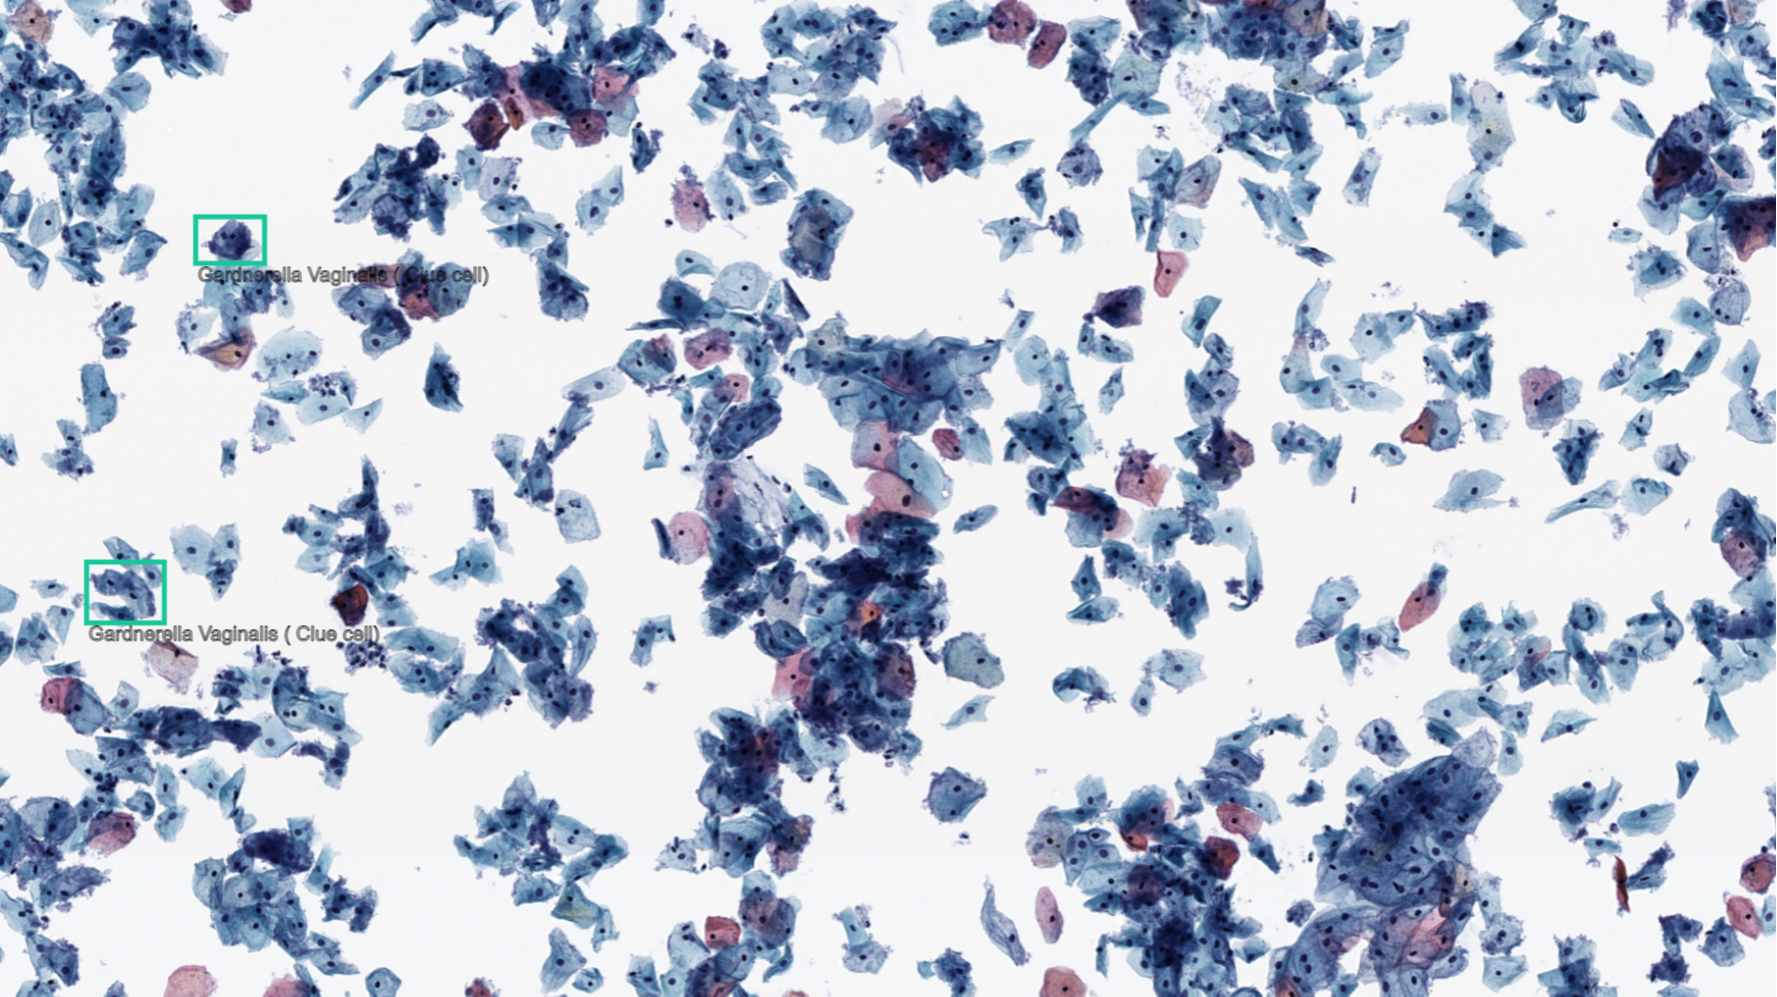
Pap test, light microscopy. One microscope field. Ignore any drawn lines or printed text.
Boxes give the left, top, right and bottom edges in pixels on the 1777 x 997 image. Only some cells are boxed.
1. Gardnerella vaginalis: left=87, top=563, right=165, bottom=623
2. Gardnerella vaginalis: left=118, top=702, right=275, bottom=772
3. Gardnerella vaginalis: left=196, top=217, right=265, bottom=264
4. Gardnerella vaginalis: left=232, top=827, right=319, bottom=877
5. Gardnerella vaginalis: left=463, top=103, right=513, bottom=153